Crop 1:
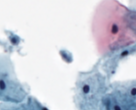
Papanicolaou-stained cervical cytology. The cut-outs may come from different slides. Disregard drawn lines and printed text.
{"finding": "Trichomonas vaginalis", "category": "organism"}
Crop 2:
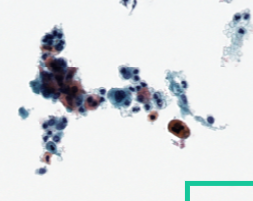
{"finding": "squamous cell carcinoma", "category": "epithelial cell abnormality, squamous"}
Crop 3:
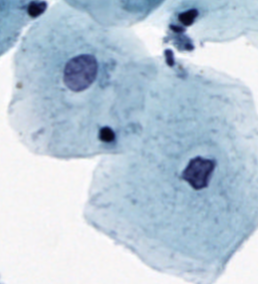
{"finding": "intermediate squamous cell(s)", "category": "normal cellular component"}
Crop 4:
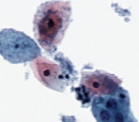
{"finding": "Gardnerella vaginalis", "category": "organism"}